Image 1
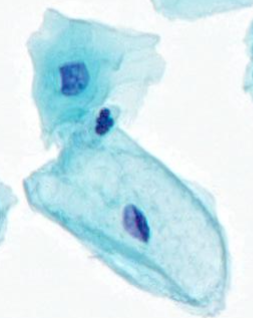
Papanicolaou-stained cervical cytology.
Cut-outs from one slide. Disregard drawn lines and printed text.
Finding: intermediate squamous cell(s)
Category: normal cellular component
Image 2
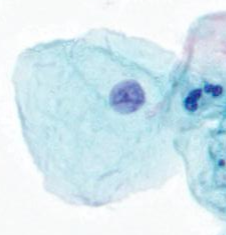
Finding: intermediate squamous cell(s)
Category: normal cellular component
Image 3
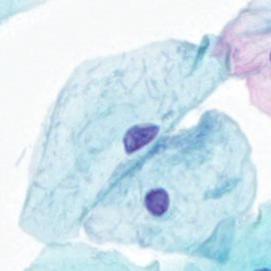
Finding: intermediate squamous cell(s)
Category: normal cellular component